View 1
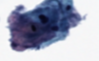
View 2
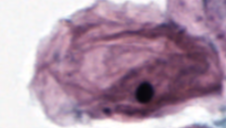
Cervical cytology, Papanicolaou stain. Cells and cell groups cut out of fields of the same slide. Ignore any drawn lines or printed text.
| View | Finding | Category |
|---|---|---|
| 1 | Gardnerella vaginalis | organism |
| 2 | superficial squamous cell(s) | normal cellular component |